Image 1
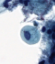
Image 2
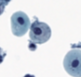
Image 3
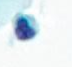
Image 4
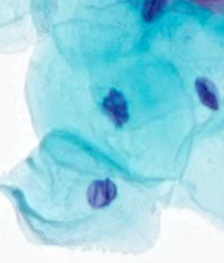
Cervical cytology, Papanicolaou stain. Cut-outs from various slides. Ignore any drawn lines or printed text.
Image 1: parabasal cell(s)
Image 2: squamous metaplasia
Image 3: neutrophil(s)
Image 4: intermediate squamous cell(s)